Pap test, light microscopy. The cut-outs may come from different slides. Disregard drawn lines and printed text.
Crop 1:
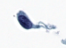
Read as high-grade squamous intraepithelial lesion (HSIL).
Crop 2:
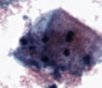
Seen here: shift in flora suggestive of bacterial vaginosis (category: organism).
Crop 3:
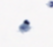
This shows Trichomonas vaginalis.
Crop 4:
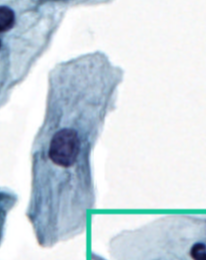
The finding here is intermediate squamous cell(s).
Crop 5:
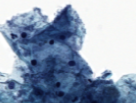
Read as shift in flora suggestive of bacterial vaginosis.
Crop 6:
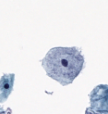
This shows shift in flora suggestive of bacterial vaginosis.
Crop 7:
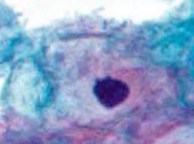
This shows ASC-US.
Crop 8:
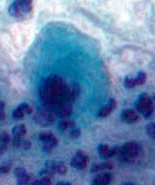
Read as ASC-US.